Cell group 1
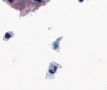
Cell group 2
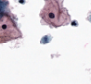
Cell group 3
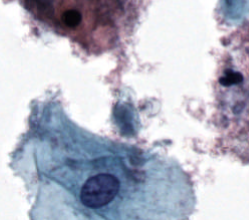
Pap test, light microscopy.
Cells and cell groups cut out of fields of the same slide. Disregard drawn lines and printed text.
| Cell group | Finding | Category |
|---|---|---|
| 1 | Trichomonas vaginalis | organism |
| 2 | Trichomonas vaginalis | organism |
| 3 | Trichomonas vaginalis | organism |